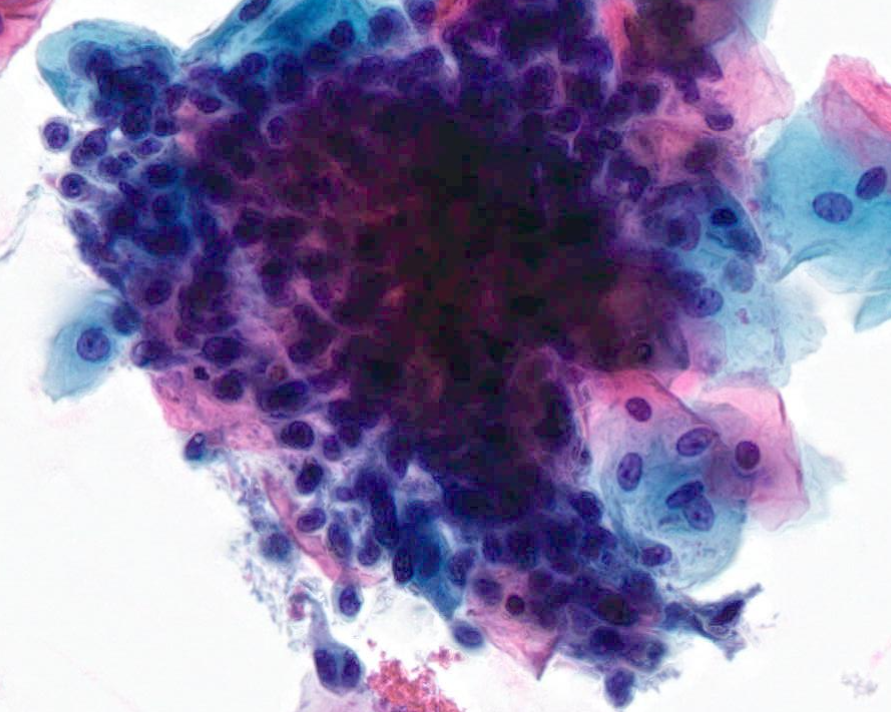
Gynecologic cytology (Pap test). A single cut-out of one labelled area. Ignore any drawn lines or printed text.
This shows endocervical cell(s).